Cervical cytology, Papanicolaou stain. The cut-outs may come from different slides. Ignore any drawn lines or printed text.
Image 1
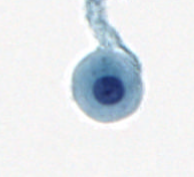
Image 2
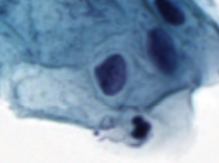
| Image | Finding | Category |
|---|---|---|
| 1 | parabasal cell(s) | normal cellular component |
| 2 | intermediate squamous cell(s) | normal cellular component |